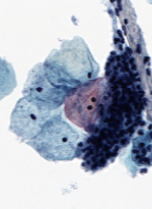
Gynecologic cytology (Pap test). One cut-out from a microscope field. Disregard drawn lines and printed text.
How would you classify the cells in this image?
The finding here is Gardnerella vaginalis.